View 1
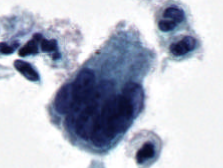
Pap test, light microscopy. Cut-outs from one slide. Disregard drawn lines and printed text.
Finding: atypical endocervical cells, favor neoplastic
Category: epithelial cell abnormality, glandular
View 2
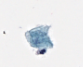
Finding: intermediate squamous cell(s)
Category: normal cellular component
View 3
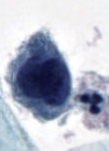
Finding: atypical glandular cells, not otherwise specified (AGC-NOS)
Category: epithelial cell abnormality, glandular
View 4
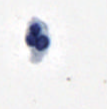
Finding: polymorphonuclear neutrophil(s)
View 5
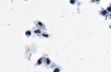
Finding: polymorphonuclear neutrophil(s)
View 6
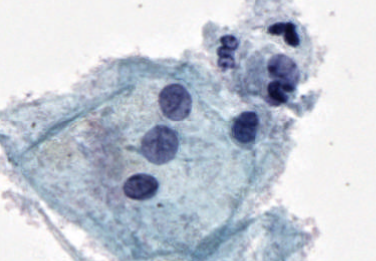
Finding: intermediate squamous cell(s)
Category: normal cellular component
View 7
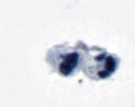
Finding: polymorphonuclear neutrophil(s)
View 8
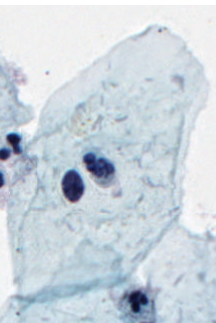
Finding: intermediate squamous cell(s)
Category: normal cellular component